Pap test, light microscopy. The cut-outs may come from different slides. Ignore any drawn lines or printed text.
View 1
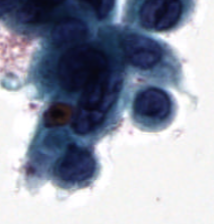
Finding: HSIL
Category: epithelial cell abnormality, squamous
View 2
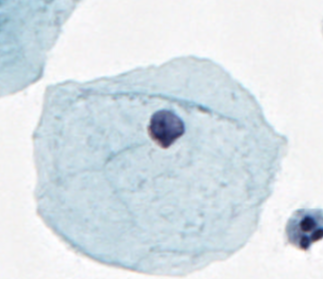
Finding: intermediate squamous cell(s)
Category: normal cellular component
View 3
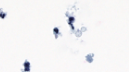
Finding: neutrophil(s)
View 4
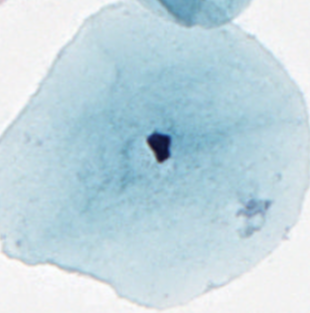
Finding: superficial squamous cell(s)
Category: normal cellular component